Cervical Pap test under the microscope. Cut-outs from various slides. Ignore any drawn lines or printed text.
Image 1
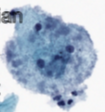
Shift in flora suggestive of bacterial vaginosis. Category: organism.
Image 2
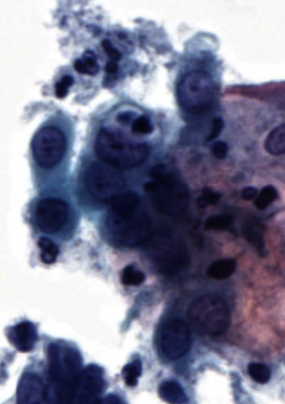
HSIL.
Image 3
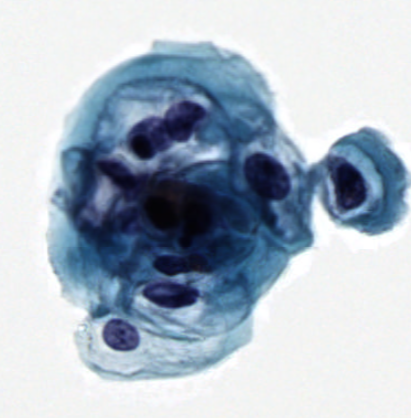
The finding here is LSIL.
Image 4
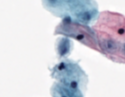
Interpretation: Trichomonas vaginalis.
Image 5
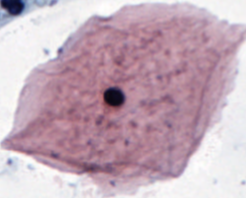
This shows superficial squamous cell(s).
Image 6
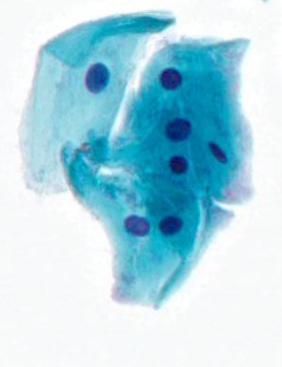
Interpretation: intermediate squamous cell(s).
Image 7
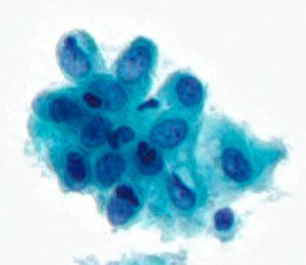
Endocervical cells with repair. Category: non-neoplastic finding.
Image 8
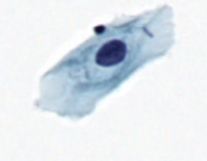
The finding here is intermediate squamous cell(s).